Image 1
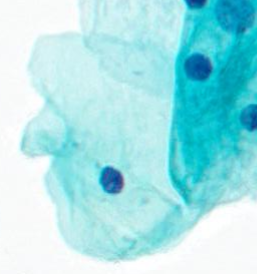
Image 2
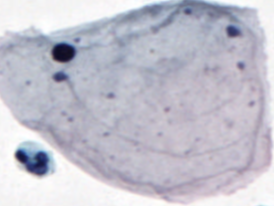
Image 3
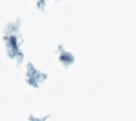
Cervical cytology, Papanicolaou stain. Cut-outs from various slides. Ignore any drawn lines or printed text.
{"image_1": "superficial squamous cell(s)", "image_2": "superficial squamous cell(s)", "image_3": "Trichomonas vaginalis"}